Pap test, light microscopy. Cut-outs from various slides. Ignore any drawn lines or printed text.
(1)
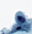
Parabasal cell(s). Category: normal cellular component.
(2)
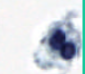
The finding here is neutrophil(s).
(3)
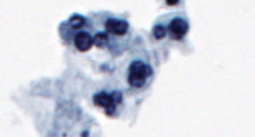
Neutrophil(s).